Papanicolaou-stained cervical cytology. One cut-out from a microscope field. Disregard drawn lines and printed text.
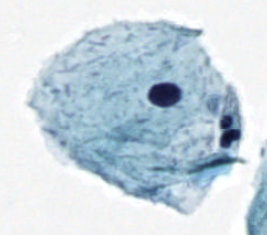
Finding: intermediate squamous cell(s)
Category: normal cellular component